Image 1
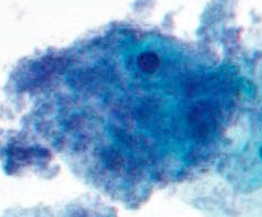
Gynecologic cytology (Pap test).
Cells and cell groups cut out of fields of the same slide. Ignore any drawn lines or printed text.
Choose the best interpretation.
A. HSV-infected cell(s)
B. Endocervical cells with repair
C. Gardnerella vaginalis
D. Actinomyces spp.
C. Gardnerella vaginalis
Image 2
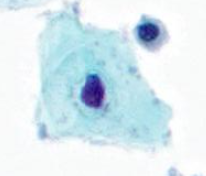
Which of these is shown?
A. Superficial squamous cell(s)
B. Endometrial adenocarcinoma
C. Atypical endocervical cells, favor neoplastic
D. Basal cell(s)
A. Superficial squamous cell(s)
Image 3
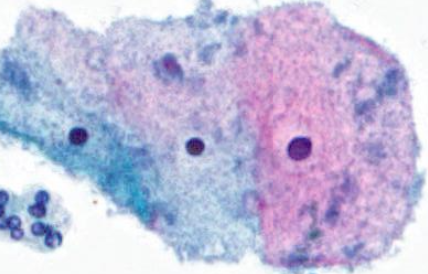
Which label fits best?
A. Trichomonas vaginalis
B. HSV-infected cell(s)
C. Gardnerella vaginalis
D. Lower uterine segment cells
C. Gardnerella vaginalis